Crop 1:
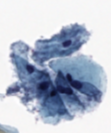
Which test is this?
Pap test, light microscopy.
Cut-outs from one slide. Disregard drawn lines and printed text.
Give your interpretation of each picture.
Read as Gardnerella vaginalis.
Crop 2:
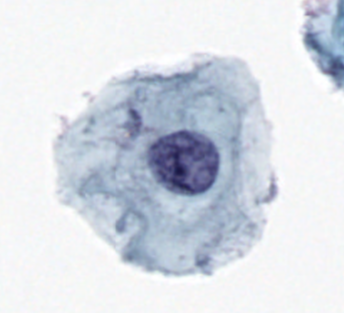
Interpretation: ASC-US.
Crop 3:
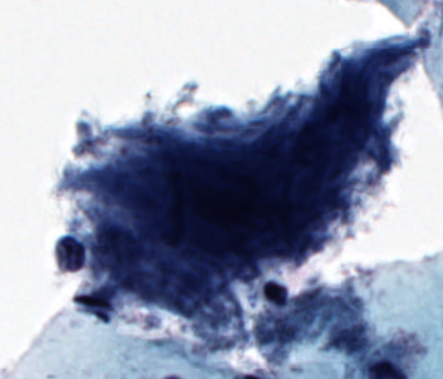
Read as bacteria morphologically consistent with Actinomyces spp.
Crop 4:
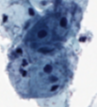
Seen here: Gardnerella vaginalis (category: organism).
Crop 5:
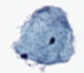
Gardnerella vaginalis.